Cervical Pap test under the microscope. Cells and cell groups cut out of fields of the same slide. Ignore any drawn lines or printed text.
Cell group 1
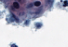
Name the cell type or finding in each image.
Interpretation: Trichomonas vaginalis.
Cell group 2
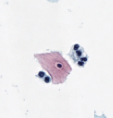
The finding here is squamous cell(s) with a perinuclear halo.
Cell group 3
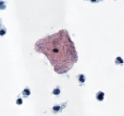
This shows superficial squamous cell(s).